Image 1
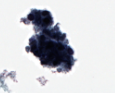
Pap test, light microscopy.
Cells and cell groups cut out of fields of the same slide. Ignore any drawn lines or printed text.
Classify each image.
High-grade squamous intraepithelial lesion (HSIL). Category: epithelial cell abnormality, squamous.
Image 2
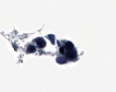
High-grade squamous intraepithelial lesion (HSIL).
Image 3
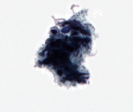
High-grade squamous intraepithelial lesion (HSIL). Category: epithelial cell abnormality, squamous.
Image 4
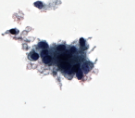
High-grade squamous intraepithelial lesion (HSIL).
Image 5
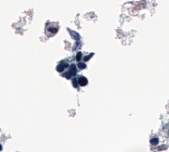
Read as high-grade squamous intraepithelial lesion (HSIL).